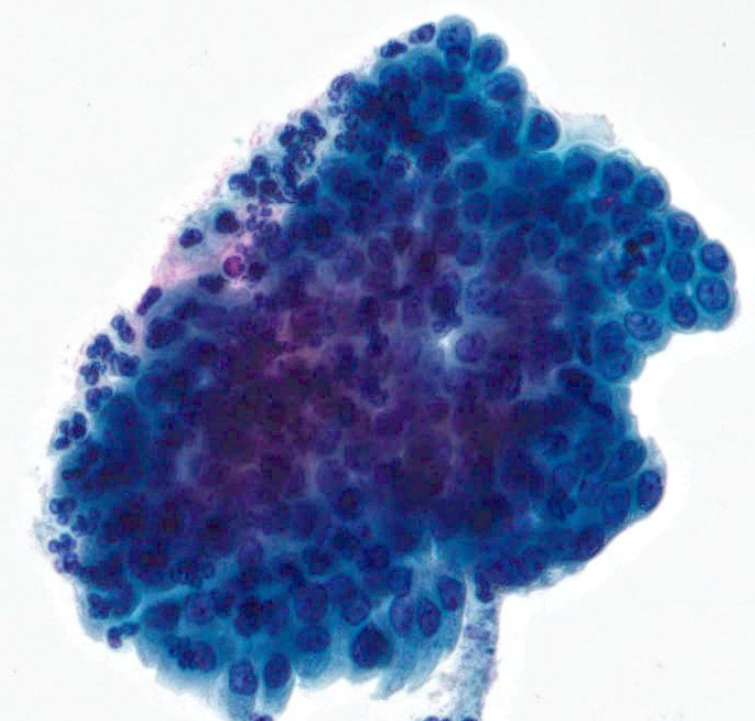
Gynecologic cytology (Pap test).
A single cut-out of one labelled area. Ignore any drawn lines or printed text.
Finding: endocervical cell(s)
Category: normal cellular component